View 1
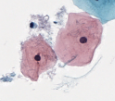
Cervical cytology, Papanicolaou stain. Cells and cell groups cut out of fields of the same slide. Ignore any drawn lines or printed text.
Interpretation: superficial squamous cell(s).
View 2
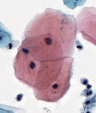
Read as superficial squamous cell(s).
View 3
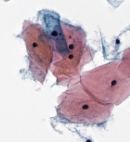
Superficial squamous cell(s). Category: normal cellular component.
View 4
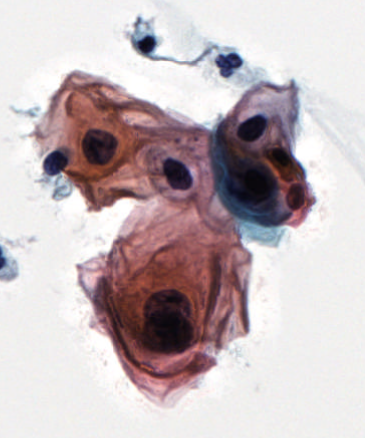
The finding here is atypical squamous cells of undetermined significance (ASC-US).
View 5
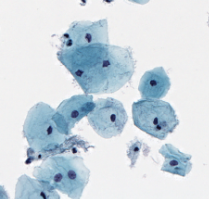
Read as intermediate squamous cell(s).